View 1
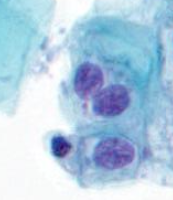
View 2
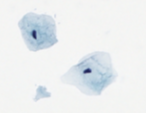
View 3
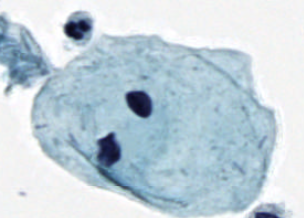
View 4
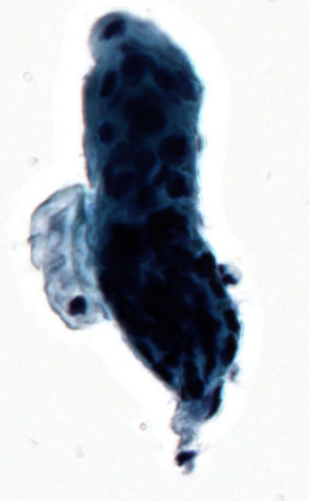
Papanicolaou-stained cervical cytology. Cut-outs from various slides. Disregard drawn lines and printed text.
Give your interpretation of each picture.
View 1: atypical squamous cells of undetermined significance (ASC-US)
View 2: superficial squamous cell(s)
View 3: intermediate squamous cell(s)
View 4: parabasal cell(s)